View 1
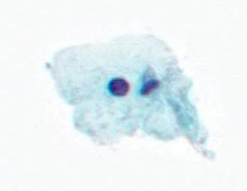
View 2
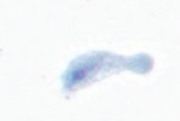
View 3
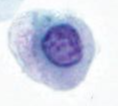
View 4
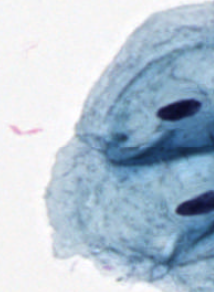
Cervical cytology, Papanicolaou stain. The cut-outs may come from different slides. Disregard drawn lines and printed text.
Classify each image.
View 1: superficial squamous cell(s)
View 2: Trichomonas vaginalis
View 3: atypical squamous cells, cannot exclude HSIL (ASC-H)
View 4: intermediate squamous cell(s)